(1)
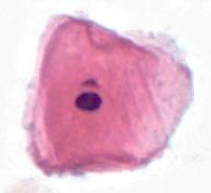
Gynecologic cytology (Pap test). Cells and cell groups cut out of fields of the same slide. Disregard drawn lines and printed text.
Superficial squamous cell(s).
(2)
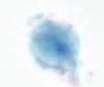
Read as Trichomonas vaginalis.
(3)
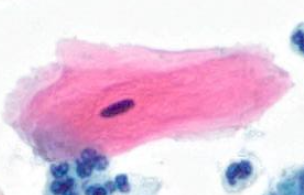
The finding here is superficial squamous cell(s).
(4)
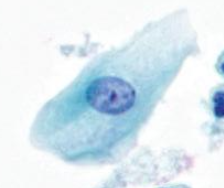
This shows intermediate squamous cell(s).
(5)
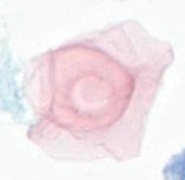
The finding here is superficial squamous cell(s).
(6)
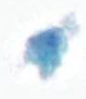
Seen here: Trichomonas vaginalis (category: organism).